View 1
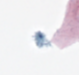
Papanicolaou-stained cervical cytology.
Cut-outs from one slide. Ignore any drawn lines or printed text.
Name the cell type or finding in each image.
Seen here: Trichomonas vaginalis (category: organism).
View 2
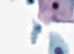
This shows Trichomonas vaginalis.
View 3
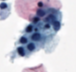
Interpretation: endocervical glandular cell(s).
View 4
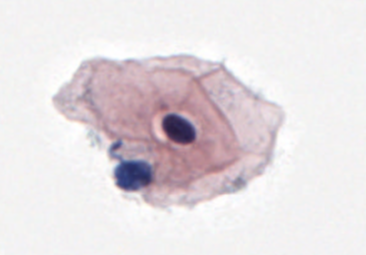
Seen here: superficial squamous cell(s) (category: normal cellular component).